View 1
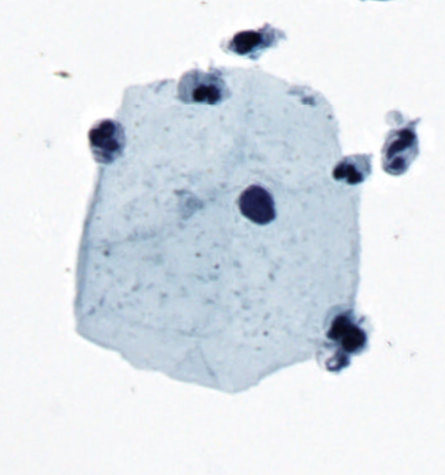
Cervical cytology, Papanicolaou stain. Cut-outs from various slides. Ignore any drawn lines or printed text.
Interpretation: superficial squamous cell(s).
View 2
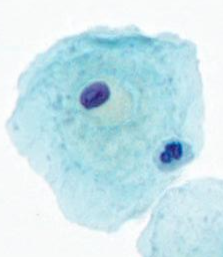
Seen here: intermediate squamous cell(s) (category: normal cellular component).
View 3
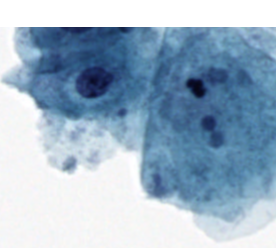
Read as intermediate squamous cell(s).